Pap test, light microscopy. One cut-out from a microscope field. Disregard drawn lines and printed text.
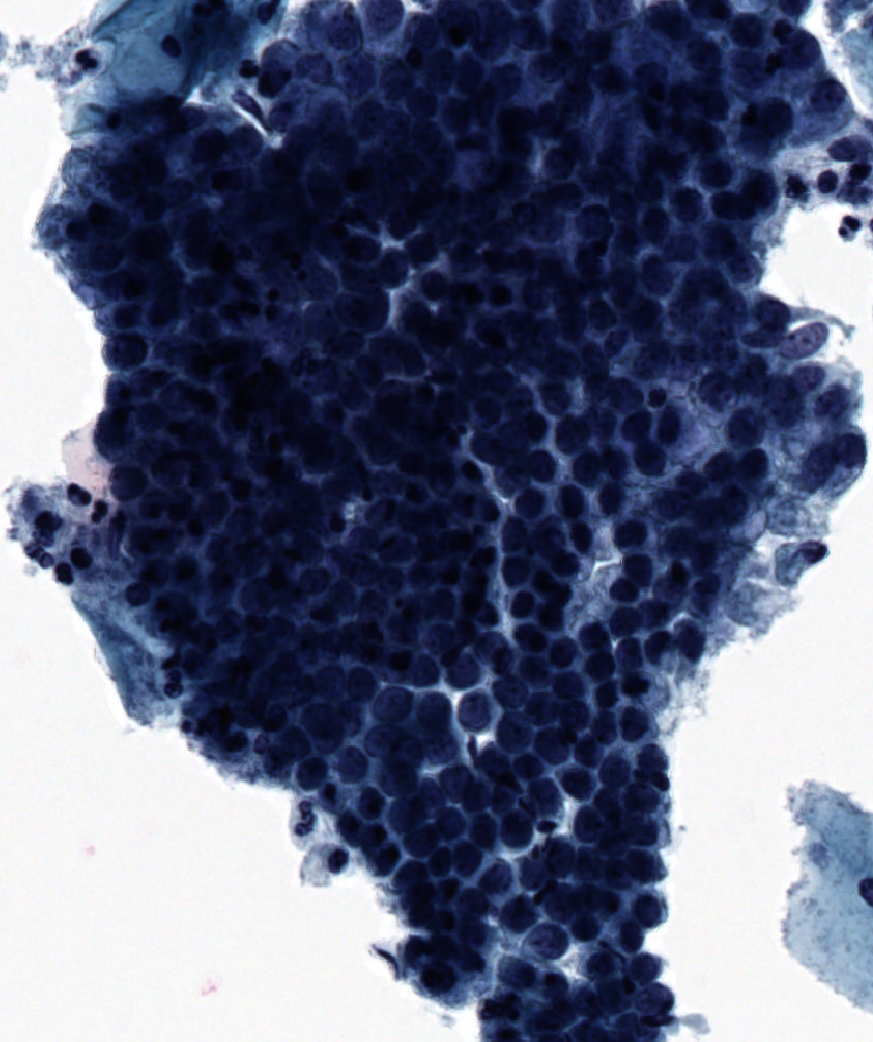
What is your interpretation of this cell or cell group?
The finding here is endocervical glandular cell(s).